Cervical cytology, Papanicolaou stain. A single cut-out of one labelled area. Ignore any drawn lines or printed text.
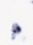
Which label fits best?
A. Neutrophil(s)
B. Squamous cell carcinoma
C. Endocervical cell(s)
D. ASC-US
A. Neutrophil(s)